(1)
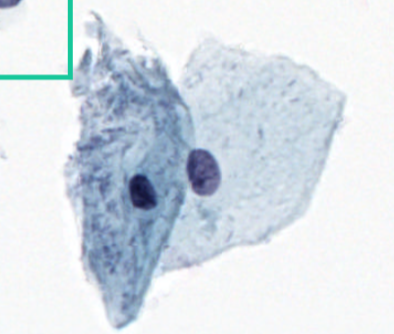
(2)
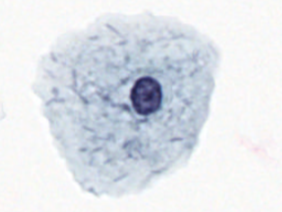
Papanicolaou-stained cervical cytology.
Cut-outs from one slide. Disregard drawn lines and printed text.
Image 1: intermediate squamous cell(s)
Image 2: squamous cell(s) with repair